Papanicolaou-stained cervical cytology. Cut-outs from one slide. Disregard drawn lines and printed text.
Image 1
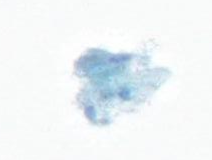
Interpretation: Trichomonas vaginalis.
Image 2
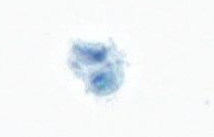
Seen here: Trichomonas vaginalis (category: organism).
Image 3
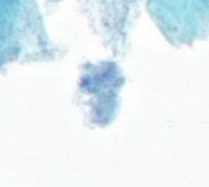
Interpretation: Trichomonas vaginalis.
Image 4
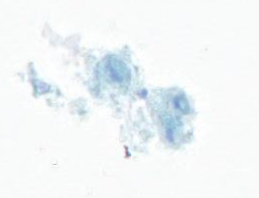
The finding here is Trichomonas vaginalis.
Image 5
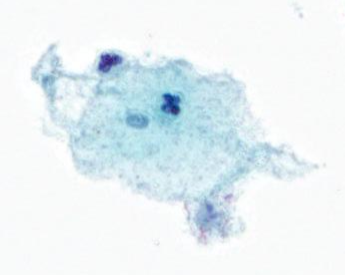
This shows Trichomonas vaginalis.